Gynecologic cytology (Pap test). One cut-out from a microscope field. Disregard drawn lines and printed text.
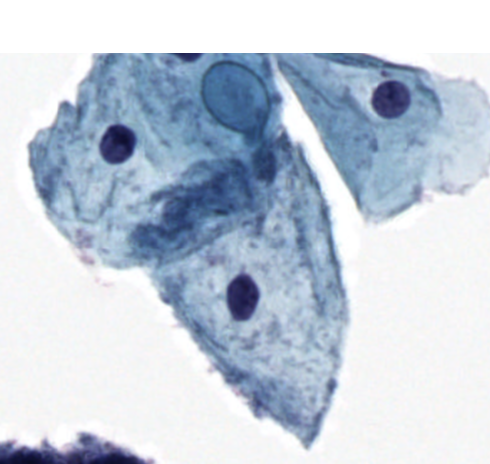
Interpretation: Gardnerella vaginalis (shift in flora suggestive of bacterial vaginosis).